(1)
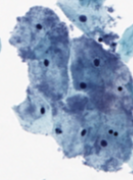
Pap test, light microscopy.
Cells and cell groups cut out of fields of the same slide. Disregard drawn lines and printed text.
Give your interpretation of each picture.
Interpretation: Gardnerella vaginalis (shift in flora suggestive of bacterial vaginosis).
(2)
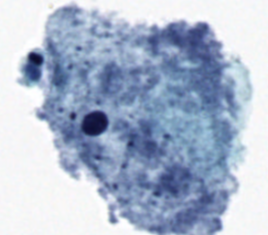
Gardnerella vaginalis (shift in flora suggestive of bacterial vaginosis). Category: organism.
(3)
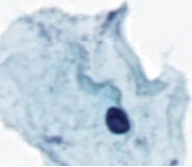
Seen here: superficial squamous cell(s) (category: normal cellular component).